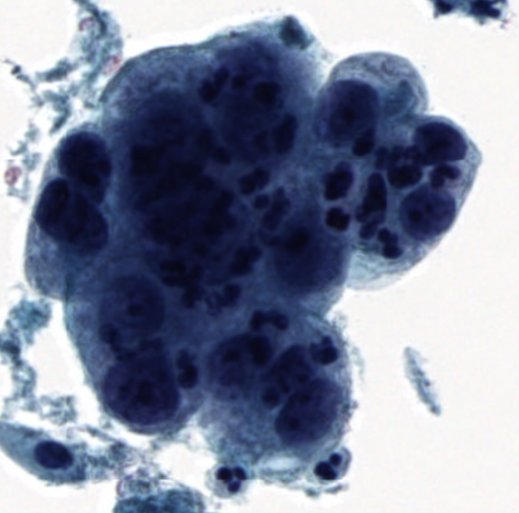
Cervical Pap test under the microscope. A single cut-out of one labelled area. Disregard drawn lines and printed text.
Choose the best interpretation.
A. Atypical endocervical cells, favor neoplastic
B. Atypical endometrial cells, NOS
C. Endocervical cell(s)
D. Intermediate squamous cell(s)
A. Atypical endocervical cells, favor neoplastic